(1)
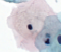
Cervical Pap test under the microscope.
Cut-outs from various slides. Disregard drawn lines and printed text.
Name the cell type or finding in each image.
Superficial squamous cell(s).
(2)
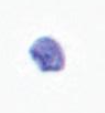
This shows lymphocyte(s).
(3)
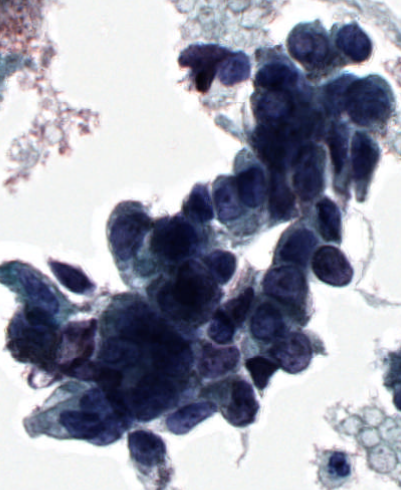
Squamous cell carcinoma (SCC). Category: epithelial cell abnormality, squamous.
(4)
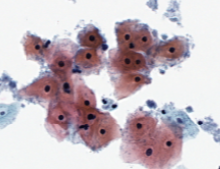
Shift in flora suggestive of bacterial vaginosis.
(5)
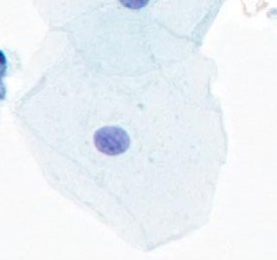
Intermediate squamous cell(s). Category: normal cellular component.
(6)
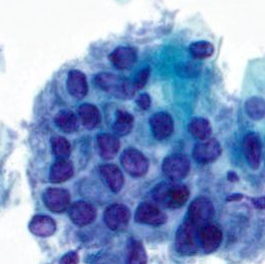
Seen here: endocervical cell(s) (category: normal cellular component).